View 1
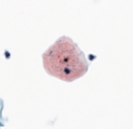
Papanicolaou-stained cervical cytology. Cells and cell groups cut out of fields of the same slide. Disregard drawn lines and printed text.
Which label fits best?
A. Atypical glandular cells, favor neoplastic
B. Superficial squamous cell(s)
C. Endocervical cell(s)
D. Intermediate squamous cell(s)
B. Superficial squamous cell(s)
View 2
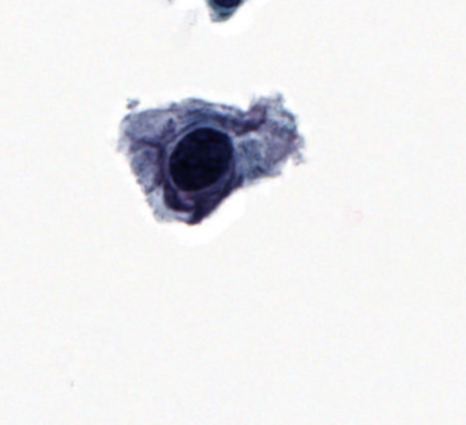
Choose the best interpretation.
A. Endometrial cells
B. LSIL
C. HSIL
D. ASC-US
B. LSIL
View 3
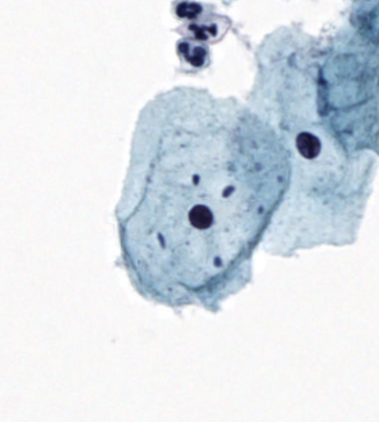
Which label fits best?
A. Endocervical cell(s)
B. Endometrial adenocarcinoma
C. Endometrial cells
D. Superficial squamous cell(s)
D. Superficial squamous cell(s)